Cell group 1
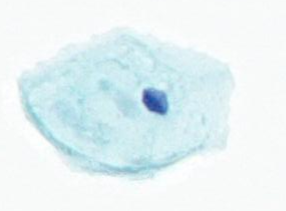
Cervical Pap test under the microscope.
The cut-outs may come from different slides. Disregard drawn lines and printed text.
Interpretation: intermediate squamous cell(s).
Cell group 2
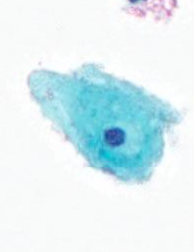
The finding here is superficial squamous cell(s).
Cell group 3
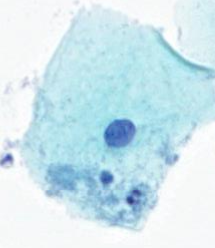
Intermediate squamous cell(s). Category: normal cellular component.
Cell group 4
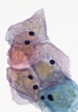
This shows superficial squamous cell(s).
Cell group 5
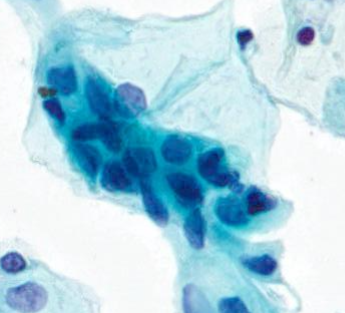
HSIL. Category: epithelial cell abnormality, squamous.